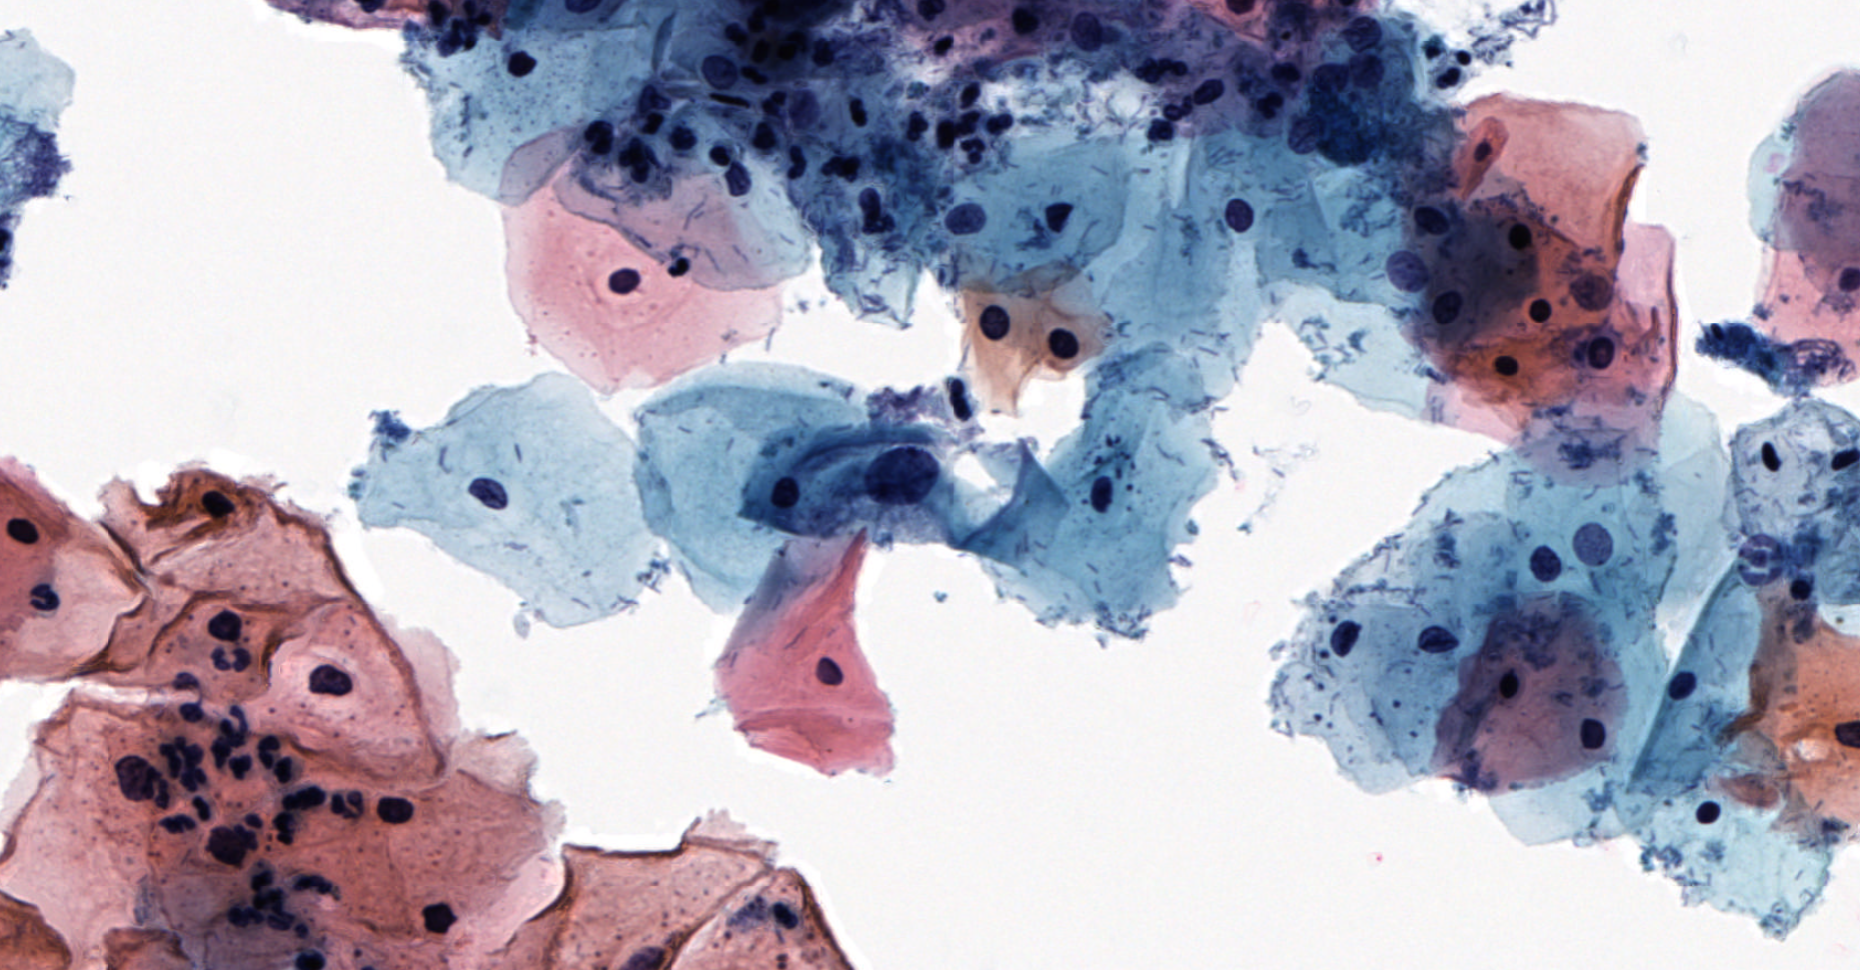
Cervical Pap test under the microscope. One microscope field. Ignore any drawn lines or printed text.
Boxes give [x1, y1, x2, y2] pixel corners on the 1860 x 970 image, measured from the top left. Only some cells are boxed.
Intermediate squamous cell(s) at [371, 3, 1692, 357]
Intermediate squamous cell(s) at [1296, 414, 1860, 860]